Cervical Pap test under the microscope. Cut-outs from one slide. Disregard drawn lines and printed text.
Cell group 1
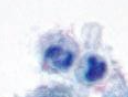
Finding: neutrophil(s)
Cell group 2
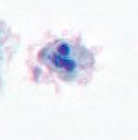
Finding: neutrophil(s)
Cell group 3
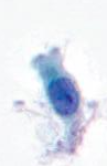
Finding: endocervical cell(s)
Category: normal cellular component
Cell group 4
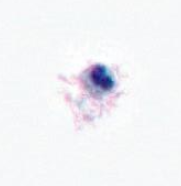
Finding: neutrophil(s)
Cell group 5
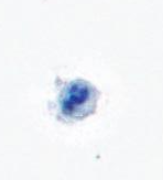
Finding: neutrophil(s)
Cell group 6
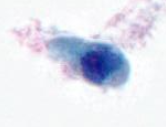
Finding: endocervical cell(s)
Category: normal cellular component